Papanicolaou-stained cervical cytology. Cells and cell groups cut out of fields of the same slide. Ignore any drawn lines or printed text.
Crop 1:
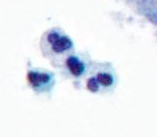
Finding: neutrophil(s)
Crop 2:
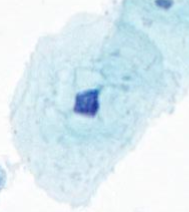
Finding: intermediate squamous cell(s)
Category: normal cellular component
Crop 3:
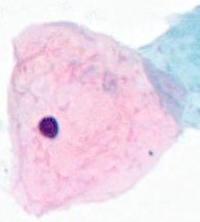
Finding: superficial squamous cell(s)
Category: normal cellular component
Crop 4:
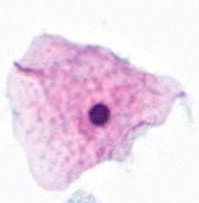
Finding: superficial squamous cell(s)
Category: normal cellular component
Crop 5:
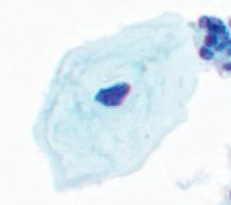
Finding: intermediate squamous cell(s)
Category: normal cellular component
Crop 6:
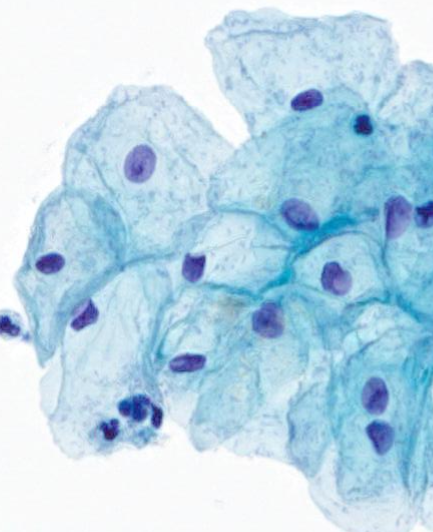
Finding: intermediate squamous cell(s)
Category: normal cellular component